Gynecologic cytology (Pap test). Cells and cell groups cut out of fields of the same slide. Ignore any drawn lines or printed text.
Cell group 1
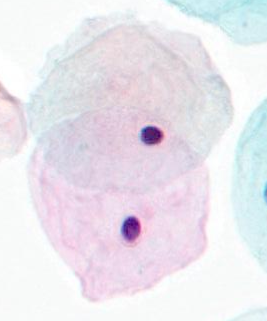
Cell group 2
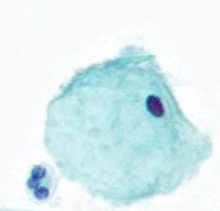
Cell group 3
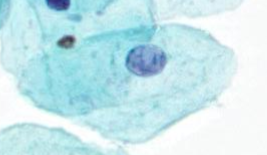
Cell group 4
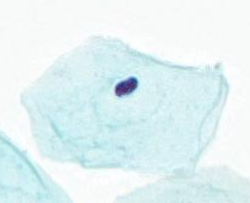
{"cell_group_1": "superficial squamous cell(s)", "cell_group_2": "superficial squamous cell(s)", "cell_group_3": "intermediate squamous cell(s)", "cell_group_4": "superficial squamous cell(s)"}